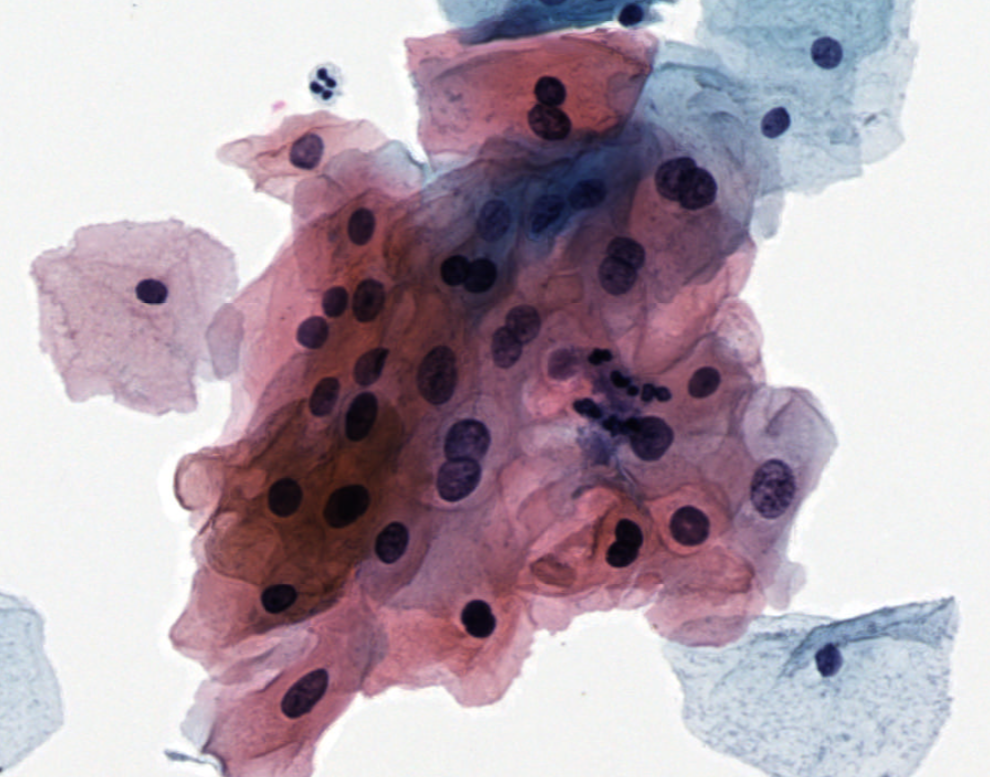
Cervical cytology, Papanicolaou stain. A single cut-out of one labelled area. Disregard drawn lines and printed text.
Interpretation: LSIL.